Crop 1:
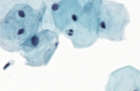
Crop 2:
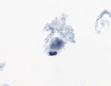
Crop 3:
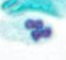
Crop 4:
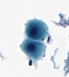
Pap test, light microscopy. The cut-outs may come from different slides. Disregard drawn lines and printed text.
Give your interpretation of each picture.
Crop 1: superficial squamous cell(s)
Crop 2: Trichomonas vaginalis
Crop 3: polymorphonuclear neutrophil(s)
Crop 4: parabasal cell(s)